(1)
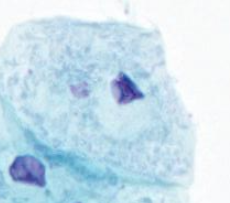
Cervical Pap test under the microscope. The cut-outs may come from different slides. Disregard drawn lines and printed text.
{"finding": "superficial squamous cell(s)", "category": "normal cellular component"}
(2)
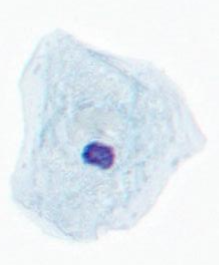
{"finding": "intermediate squamous cell(s)", "category": "normal cellular component"}
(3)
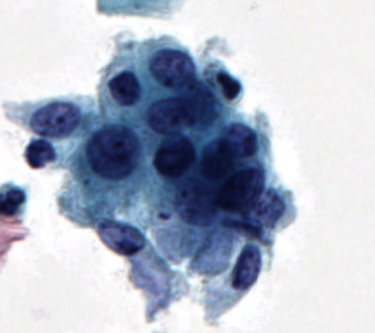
{"finding": "endocervical cell(s)", "category": "normal cellular component"}
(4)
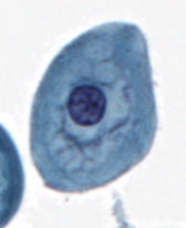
{"finding": "squamous metaplasia", "category": "non-neoplastic finding"}
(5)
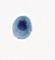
{"finding": "parabasal cell(s)", "category": "normal cellular component"}